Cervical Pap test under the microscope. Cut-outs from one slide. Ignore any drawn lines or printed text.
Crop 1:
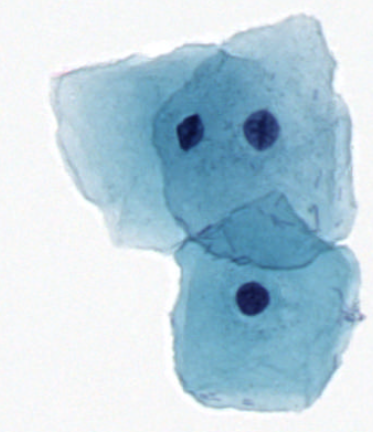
Seen here: intermediate squamous cell(s) (category: normal cellular component).
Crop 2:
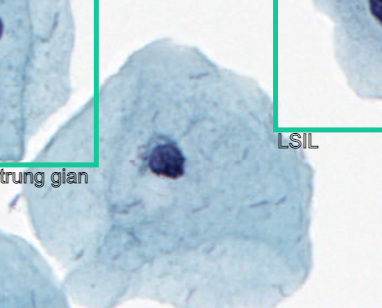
Seen here: intermediate squamous cell(s) (category: normal cellular component).
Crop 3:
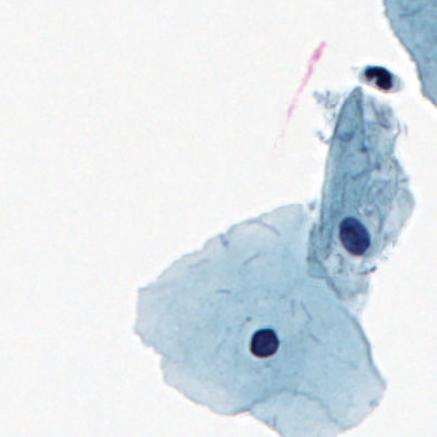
Seen here: intermediate squamous cell(s) (category: normal cellular component).
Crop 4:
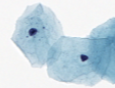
Seen here: intermediate squamous cell(s) (category: normal cellular component).
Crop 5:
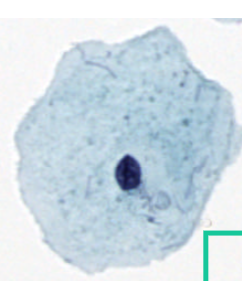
Interpretation: intermediate squamous cell(s).